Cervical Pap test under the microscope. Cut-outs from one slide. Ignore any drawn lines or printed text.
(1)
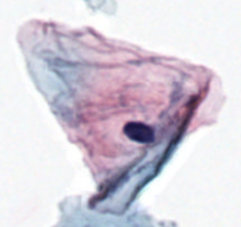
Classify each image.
This shows superficial squamous cell(s).
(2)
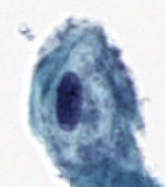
Seen here: atypical squamous cells of undetermined significance (ASC-US) (category: epithelial cell abnormality, squamous).
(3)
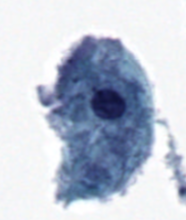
Read as Gardnerella vaginalis.
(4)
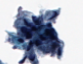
Seen here: endocervical cell(s) (category: normal cellular component).
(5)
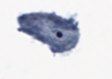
Gardnerella vaginalis.
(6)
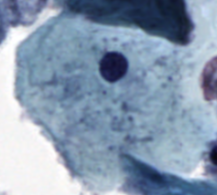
The finding here is superficial squamous cell(s).